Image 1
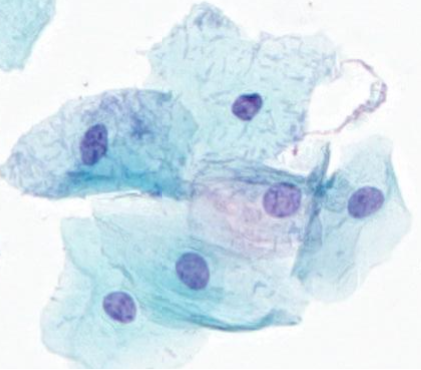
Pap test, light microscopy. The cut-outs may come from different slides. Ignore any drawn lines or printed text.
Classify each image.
Seen here: intermediate squamous cell(s) (category: normal cellular component).
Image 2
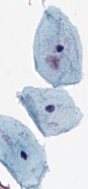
The finding here is intermediate squamous cell(s).
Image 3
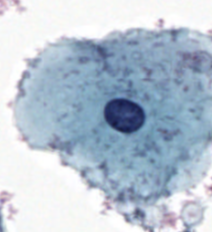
This shows intermediate squamous cell(s).
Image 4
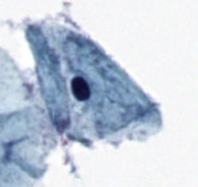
The finding here is superficial squamous cell(s).
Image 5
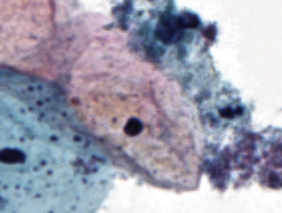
Superficial squamous cell(s). Category: normal cellular component.